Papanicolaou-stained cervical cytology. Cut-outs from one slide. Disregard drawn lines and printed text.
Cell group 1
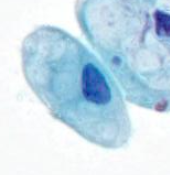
{"finding": "squamous metaplasia", "category": "non-neoplastic finding"}
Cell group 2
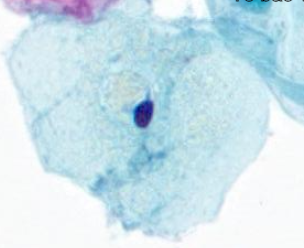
{"finding": "superficial squamous cell(s)", "category": "normal cellular component"}
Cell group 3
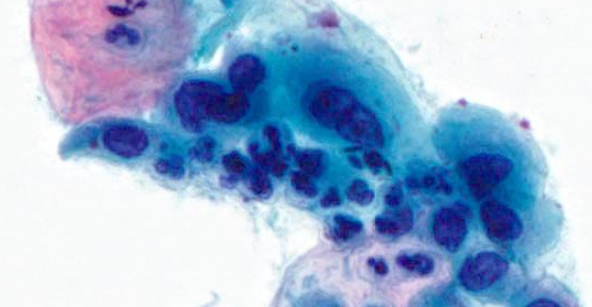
{"finding": "HSIL", "category": "epithelial cell abnormality, squamous"}